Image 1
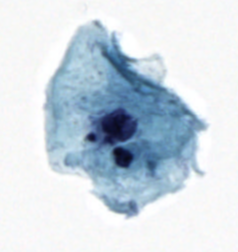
Pap test, light microscopy.
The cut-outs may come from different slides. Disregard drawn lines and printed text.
This shows intermediate squamous cell(s).
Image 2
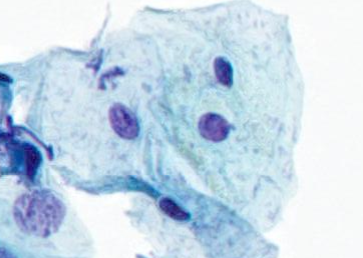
Seen here: atypical squamous cells of undetermined significance (ASC-US) (category: epithelial cell abnormality, squamous).
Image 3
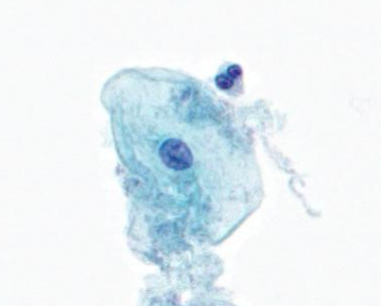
Intermediate squamous cell(s). Category: normal cellular component.
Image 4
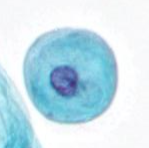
This shows squamous metaplasia.
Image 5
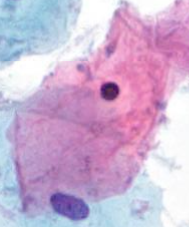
Read as superficial squamous cell(s).
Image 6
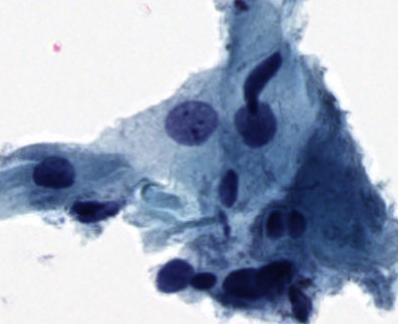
This shows intermediate squamous cell(s).